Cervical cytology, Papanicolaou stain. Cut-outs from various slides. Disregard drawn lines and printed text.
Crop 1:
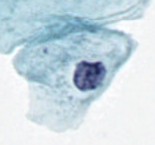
Intermediate squamous cell(s). Category: normal cellular component.
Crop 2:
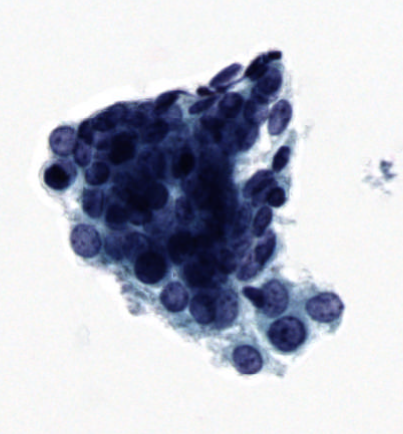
High-grade squamous intraepithelial lesion (HSIL). Category: epithelial cell abnormality, squamous.
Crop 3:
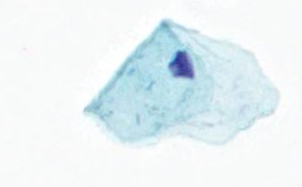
Superficial squamous cell(s).
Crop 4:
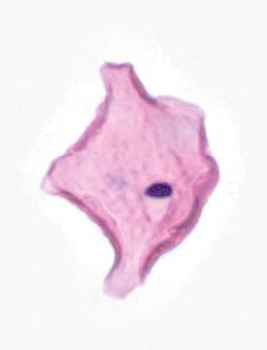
This shows superficial squamous cell(s).